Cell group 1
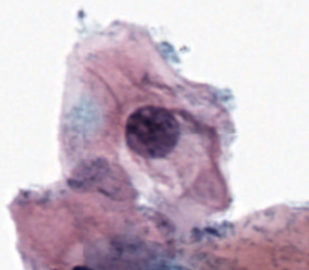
Cervical cytology, Papanicolaou stain.
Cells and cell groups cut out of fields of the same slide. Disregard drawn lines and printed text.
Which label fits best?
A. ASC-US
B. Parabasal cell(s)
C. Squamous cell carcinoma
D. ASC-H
A. ASC-US
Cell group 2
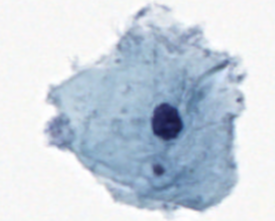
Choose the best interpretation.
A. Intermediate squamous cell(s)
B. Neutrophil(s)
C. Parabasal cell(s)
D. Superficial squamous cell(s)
A. Intermediate squamous cell(s)